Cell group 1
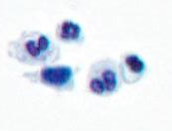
Cervical cytology, Papanicolaou stain.
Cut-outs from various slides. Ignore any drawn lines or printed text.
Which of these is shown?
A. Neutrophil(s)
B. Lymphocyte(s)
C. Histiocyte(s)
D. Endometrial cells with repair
A. Neutrophil(s)
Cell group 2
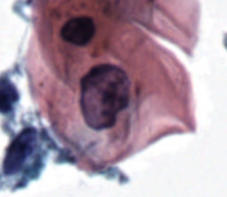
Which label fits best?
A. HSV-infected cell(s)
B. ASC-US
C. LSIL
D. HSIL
B. ASC-US
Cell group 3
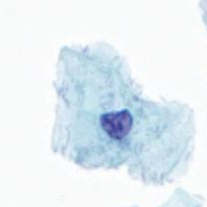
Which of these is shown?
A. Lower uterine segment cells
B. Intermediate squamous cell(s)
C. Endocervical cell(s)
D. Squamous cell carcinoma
B. Intermediate squamous cell(s)